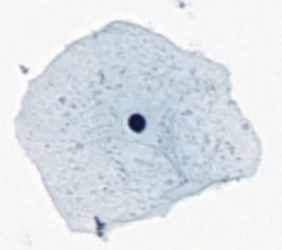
Pap test, light microscopy.
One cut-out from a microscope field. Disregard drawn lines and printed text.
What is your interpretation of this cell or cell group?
Seen here: superficial squamous cell(s) (category: normal cellular component).